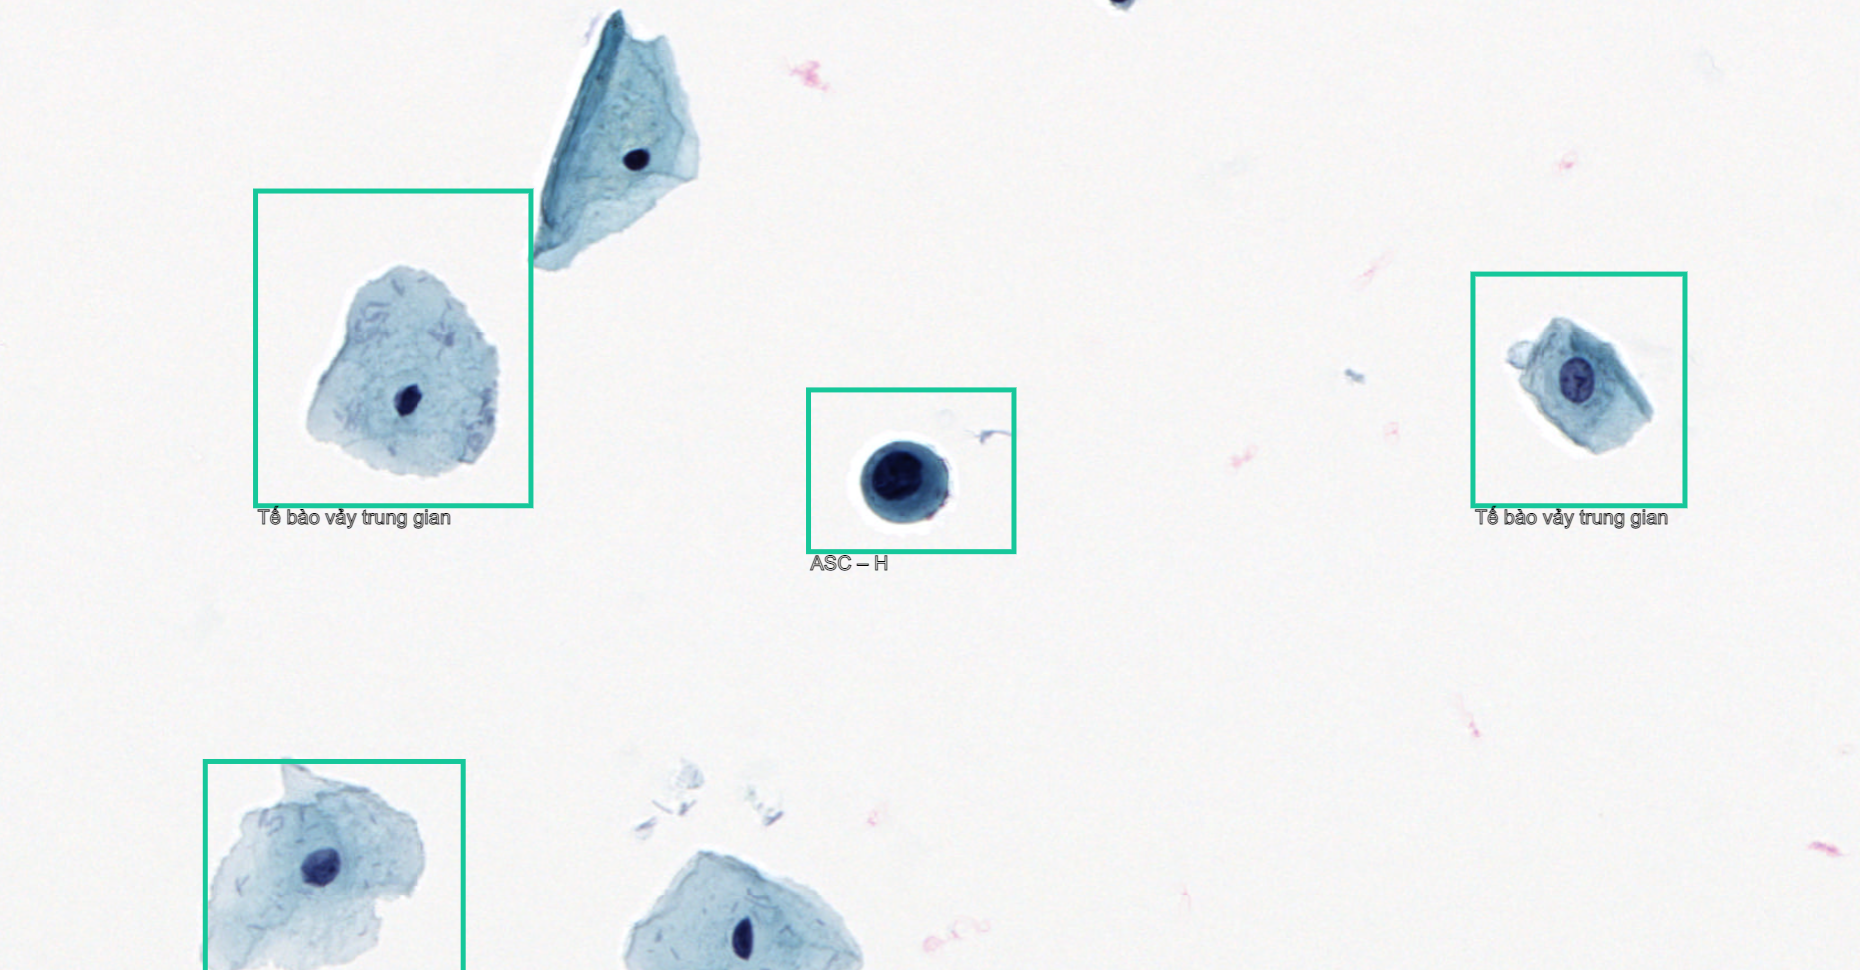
Papanicolaou-stained cervical cytology.
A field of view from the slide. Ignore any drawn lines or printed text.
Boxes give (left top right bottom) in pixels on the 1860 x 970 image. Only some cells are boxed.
Intermediate squamous cell(s) at (256 191 531 506)
Superficial squamous cell(s) at (498 0 763 296)
Superficial squamous cell(s) at (568 823 885 970)
Squamous metaplasia at (809 390 1014 552)
Intermediate squamous cell(s) at (1473 274 1685 506)